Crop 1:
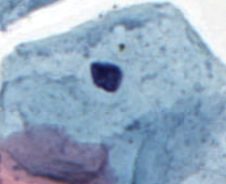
Pap test, light microscopy.
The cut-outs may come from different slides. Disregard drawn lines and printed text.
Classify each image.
Intermediate squamous cell(s). Category: normal cellular component.
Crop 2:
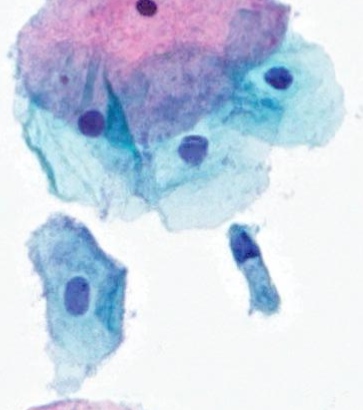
Intermediate squamous cell(s).
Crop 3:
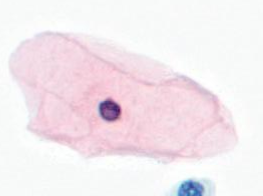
Interpretation: superficial squamous cell(s).
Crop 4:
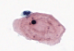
Read as superficial squamous cell(s).
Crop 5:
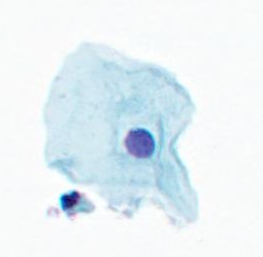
Interpretation: intermediate squamous cell(s).
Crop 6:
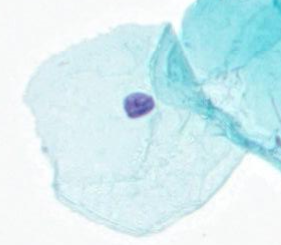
Intermediate squamous cell(s).